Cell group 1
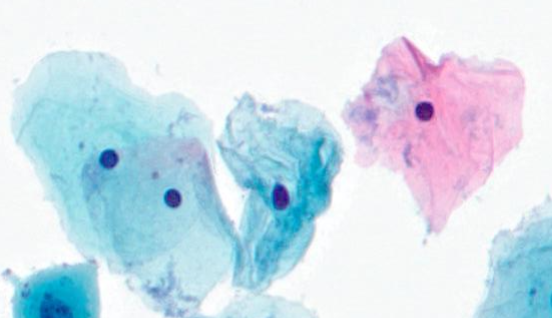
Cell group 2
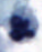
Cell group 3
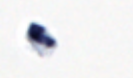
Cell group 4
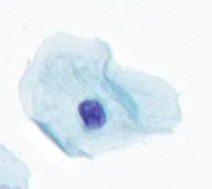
Cervical cytology, Papanicolaou stain.
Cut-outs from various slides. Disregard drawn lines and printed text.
Cell group 1: superficial squamous cell(s)
Cell group 2: polymorphonuclear neutrophil(s)
Cell group 3: polymorphonuclear neutrophil(s)
Cell group 4: intermediate squamous cell(s)